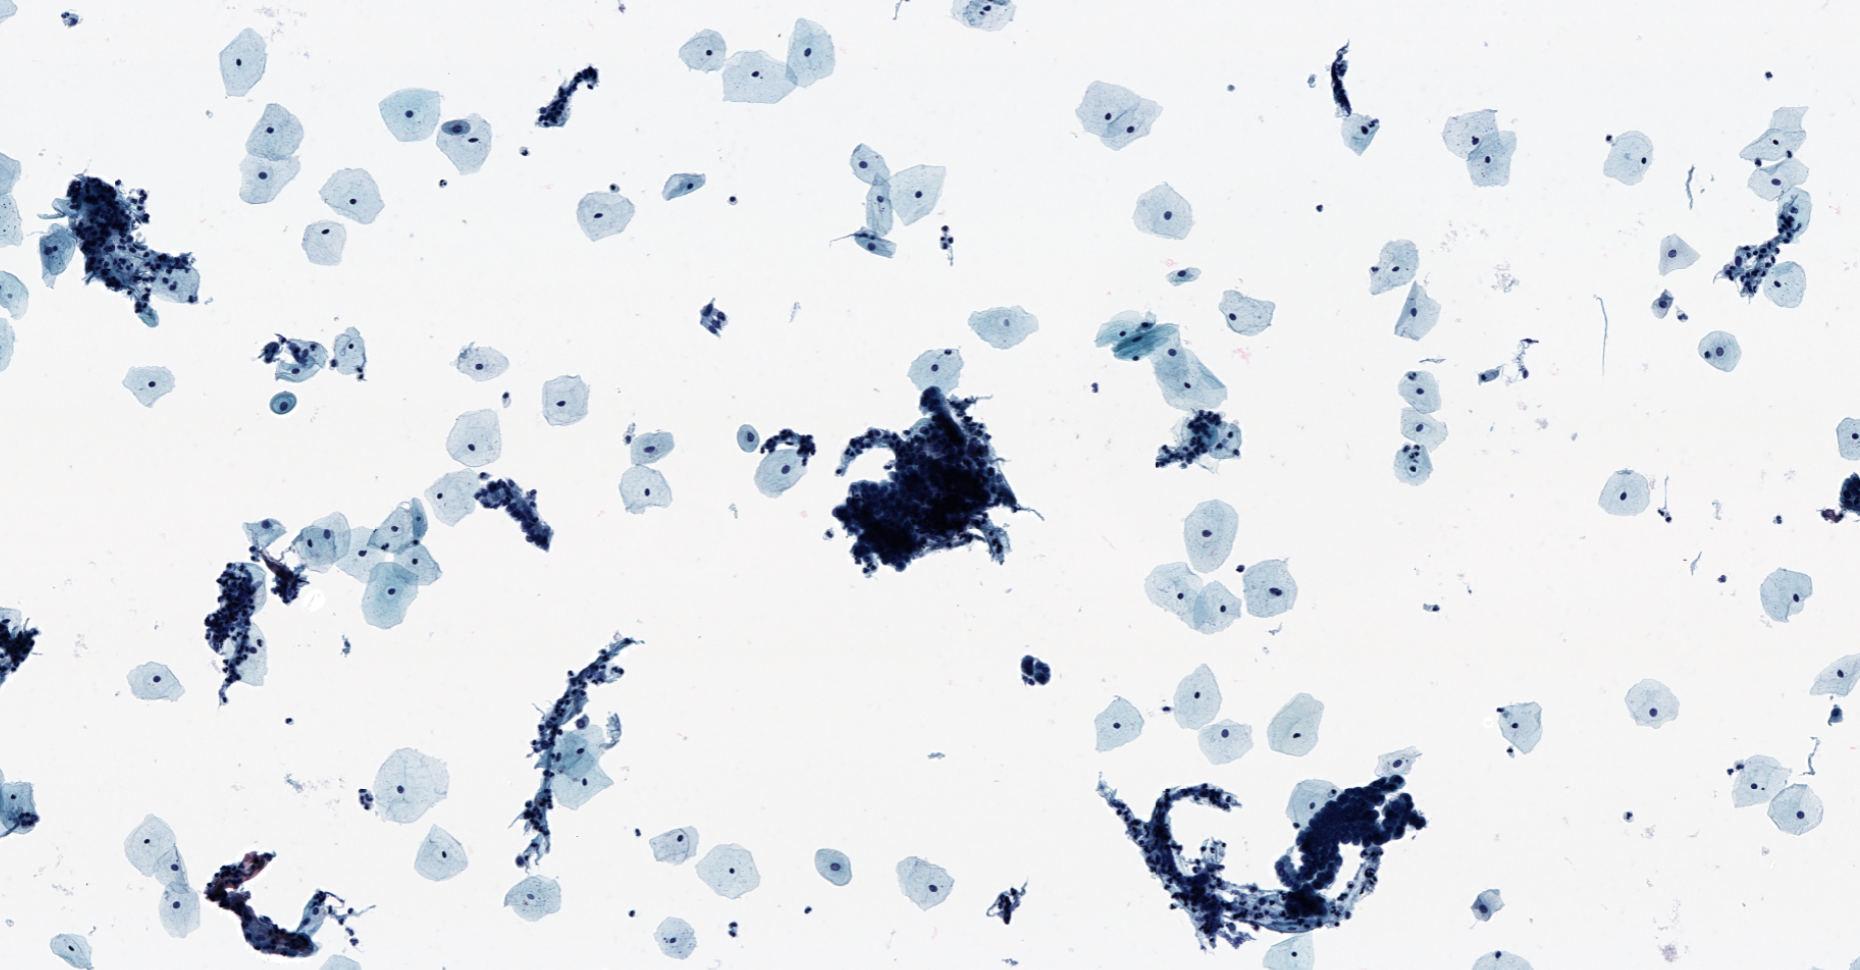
Pap test, light microscopy.
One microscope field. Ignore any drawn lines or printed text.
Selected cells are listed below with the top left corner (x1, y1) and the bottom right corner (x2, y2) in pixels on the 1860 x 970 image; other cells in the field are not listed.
1. Parabasal cell(s): x1=257, y1=387, x2=324, y2=426
2. Parabasal cell(s): x1=429, y1=112, x2=481, y2=149
3. Neutrophil(s): x1=476, y1=623, x2=671, y2=868
4. Endocervical glandular cell(s): x1=695, y1=294, x2=745, y2=351
5. Neutrophil(s): x1=1304, y1=193, x2=1342, y2=231
6. Neutrophil(s): x1=1599, y1=792, x2=1644, y2=830